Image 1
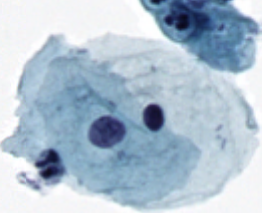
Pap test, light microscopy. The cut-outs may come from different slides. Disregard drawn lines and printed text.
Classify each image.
Interpretation: intermediate squamous cell(s).
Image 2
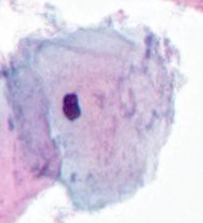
This shows superficial squamous cell(s).
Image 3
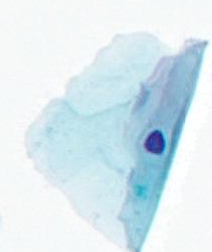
Interpretation: superficial squamous cell(s).
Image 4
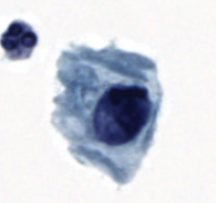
ASC-H. Category: epithelial cell abnormality, squamous.
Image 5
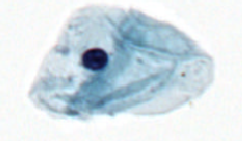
This shows atypical squamous cells of undetermined significance (ASC-US).